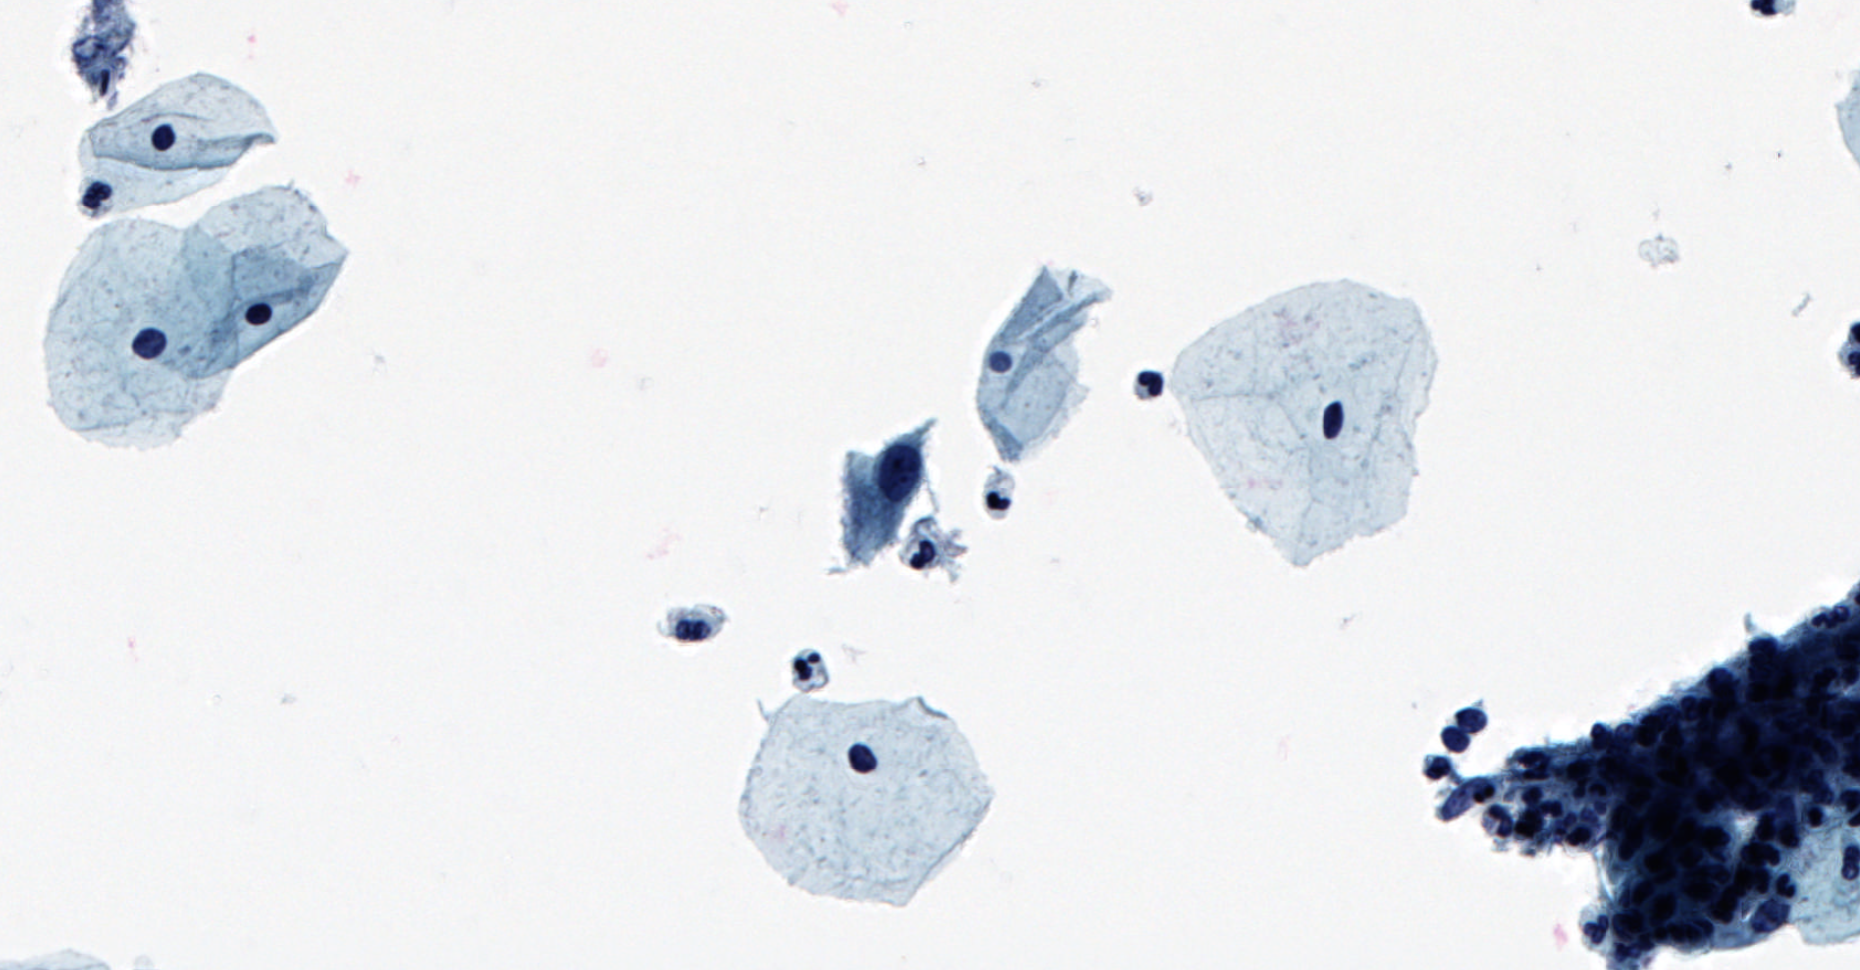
Pap test, light microscopy.
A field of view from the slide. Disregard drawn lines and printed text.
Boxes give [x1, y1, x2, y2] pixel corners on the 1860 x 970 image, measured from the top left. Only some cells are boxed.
Intermediate squamous cell(s) at [48, 86, 446, 493]
Polymorphonuclear neutrophil(s) at [627, 528, 750, 657]
Superficial squamous cell(s) at [728, 654, 1038, 952]
Squamous cell(s) with repair at [815, 416, 981, 602]
Superficial squamous cell(s) at [1145, 246, 1493, 595]
Polymorphonuclear neutrophil(s) at [1407, 606, 1856, 965]